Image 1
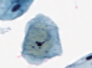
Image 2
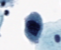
Pap test, light microscopy.
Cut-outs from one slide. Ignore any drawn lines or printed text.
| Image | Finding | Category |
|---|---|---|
| 1 | pregnancy-associated change | non-neoplastic finding |
| 2 | HSIL | epithelial cell abnormality, squamous |